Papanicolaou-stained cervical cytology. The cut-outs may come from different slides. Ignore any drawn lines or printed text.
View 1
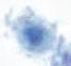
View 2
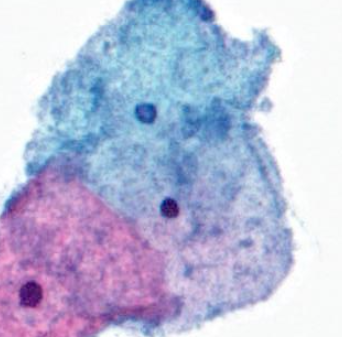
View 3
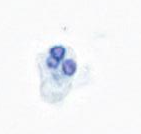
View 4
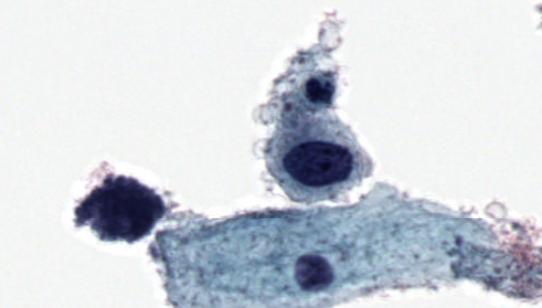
View 1: Trichomonas vaginalis
View 2: shift in flora suggestive of bacterial vaginosis
View 3: polymorphonuclear neutrophil(s)
View 4: ASC-H